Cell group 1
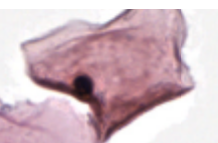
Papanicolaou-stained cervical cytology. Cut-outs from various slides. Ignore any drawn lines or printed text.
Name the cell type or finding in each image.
This shows superficial squamous cell(s).
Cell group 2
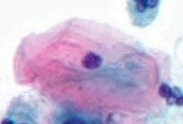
This shows superficial squamous cell(s).
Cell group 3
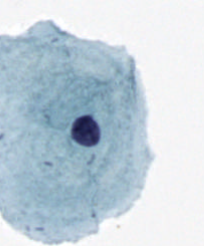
Superficial squamous cell(s). Category: normal cellular component.
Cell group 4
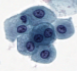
Seen here: squamous metaplasia (category: non-neoplastic finding).
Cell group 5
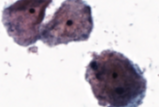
Read as Gardnerella vaginalis (shift in flora suggestive of bacterial vaginosis).
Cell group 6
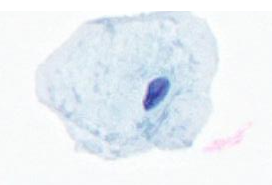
Interpretation: intermediate squamous cell(s).